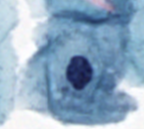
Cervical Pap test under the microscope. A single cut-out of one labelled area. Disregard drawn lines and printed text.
{"finding": "intermediate squamous cell(s)", "category": "normal cellular component"}